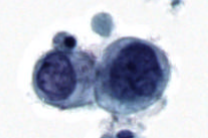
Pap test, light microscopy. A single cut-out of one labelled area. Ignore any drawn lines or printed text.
High-grade squamous intraepithelial lesion (HSIL).